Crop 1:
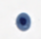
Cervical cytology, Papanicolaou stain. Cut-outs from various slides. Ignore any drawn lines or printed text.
Finding: squamous metaplasia
Category: non-neoplastic finding
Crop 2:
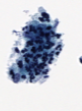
Finding: neutrophil(s)
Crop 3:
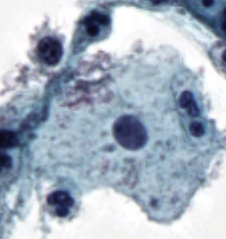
Finding: intermediate squamous cell(s)
Category: normal cellular component
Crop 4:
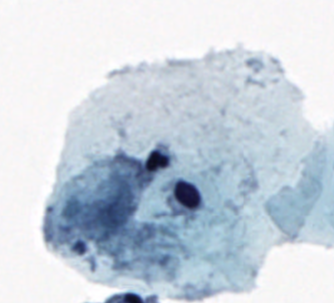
Finding: superficial squamous cell(s)
Category: normal cellular component
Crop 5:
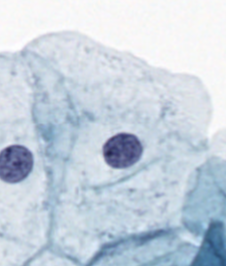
Finding: intermediate squamous cell(s)
Category: normal cellular component
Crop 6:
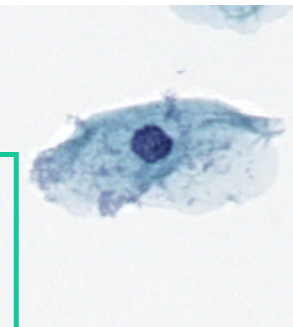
Finding: intermediate squamous cell(s)
Category: normal cellular component
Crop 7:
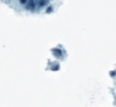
Finding: Trichomonas vaginalis
Category: organism
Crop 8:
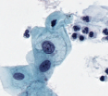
Finding: atypical squamous cells of undetermined significance (ASC-US)
Category: epithelial cell abnormality, squamous